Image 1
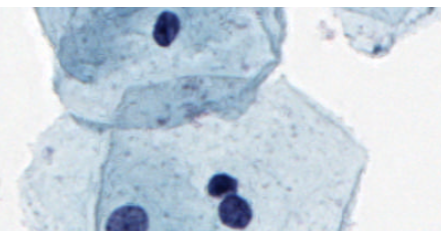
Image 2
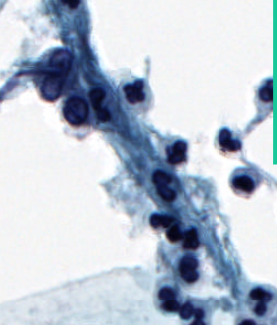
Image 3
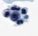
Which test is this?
Pap test, light microscopy.
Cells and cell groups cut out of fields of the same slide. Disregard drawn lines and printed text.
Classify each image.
Image 1: intermediate squamous cell(s)
Image 2: polymorphonuclear neutrophil(s)
Image 3: polymorphonuclear neutrophil(s)